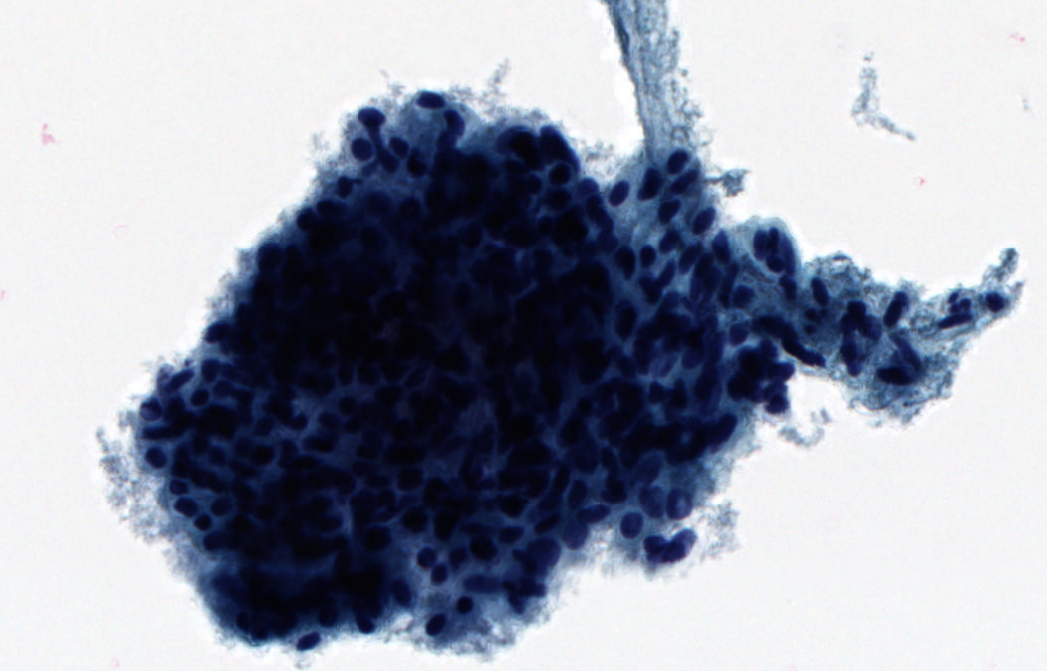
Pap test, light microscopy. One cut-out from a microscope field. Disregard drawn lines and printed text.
Read as parabasal cell(s).